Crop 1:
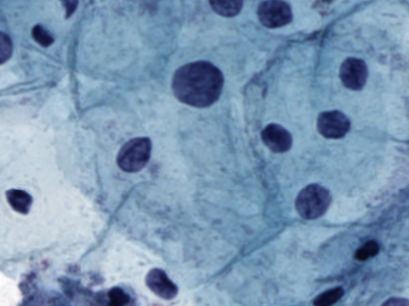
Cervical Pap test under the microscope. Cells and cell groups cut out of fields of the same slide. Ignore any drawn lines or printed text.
Interpretation: intermediate squamous cell(s).
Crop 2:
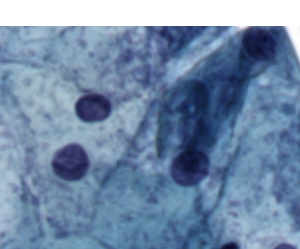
Seen here: shift in flora suggestive of bacterial vaginosis (category: organism).
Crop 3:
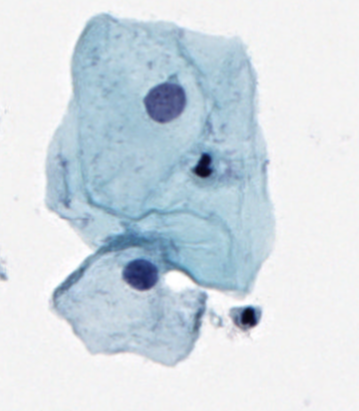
This shows intermediate squamous cell(s).
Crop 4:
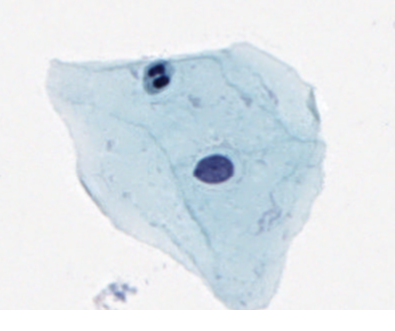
The finding here is intermediate squamous cell(s).